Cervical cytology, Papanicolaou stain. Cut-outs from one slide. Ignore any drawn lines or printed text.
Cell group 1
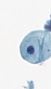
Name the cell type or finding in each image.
Parabasal cell(s).
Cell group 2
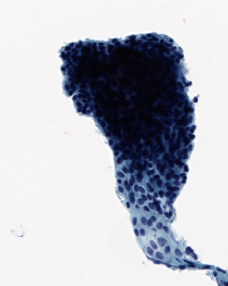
The finding here is parabasal cell(s).
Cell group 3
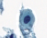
The finding here is parabasal cell(s).
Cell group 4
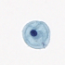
Squamous cell(s) with a perinuclear halo.
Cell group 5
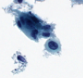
Interpretation: parabasal cell(s).